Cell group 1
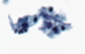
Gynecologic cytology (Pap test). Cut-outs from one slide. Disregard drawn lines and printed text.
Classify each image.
This shows neutrophil(s).
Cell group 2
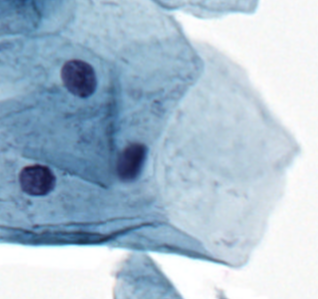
The finding here is intermediate squamous cell(s).
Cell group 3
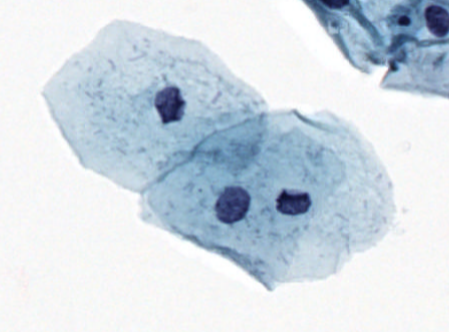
Read as intermediate squamous cell(s).
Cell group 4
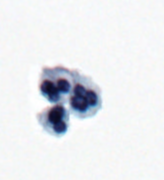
Read as neutrophil(s).